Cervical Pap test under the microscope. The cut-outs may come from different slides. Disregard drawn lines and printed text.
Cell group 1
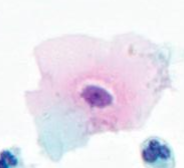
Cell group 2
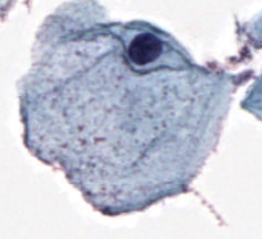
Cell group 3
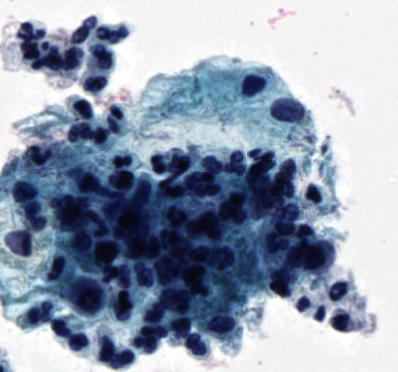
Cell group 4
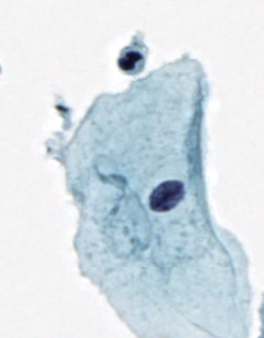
{"cell_group_1": "superficial squamous cell(s)", "cell_group_2": "intermediate squamous cell(s)", "cell_group_3": "neutrophil(s)", "cell_group_4": "intermediate squamous cell(s)"}